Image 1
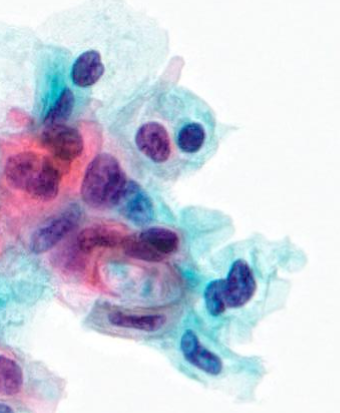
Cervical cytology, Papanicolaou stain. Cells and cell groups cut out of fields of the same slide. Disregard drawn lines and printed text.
Interpretation: atypical squamous cells, cannot exclude HSIL (ASC-H).
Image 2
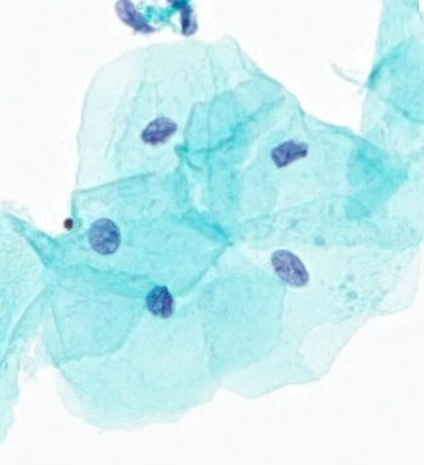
Intermediate squamous cell(s). Category: normal cellular component.